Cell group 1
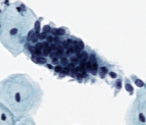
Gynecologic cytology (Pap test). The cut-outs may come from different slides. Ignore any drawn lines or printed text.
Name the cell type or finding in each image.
The finding here is endocervical cell(s).
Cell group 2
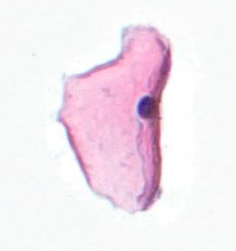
This shows superficial squamous cell(s).
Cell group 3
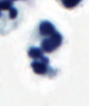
The finding here is neutrophil(s).
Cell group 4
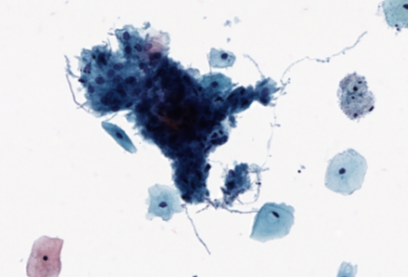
This shows fungal organisms morphologically consistent with Candida spp.
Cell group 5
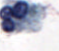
Neutrophil(s).